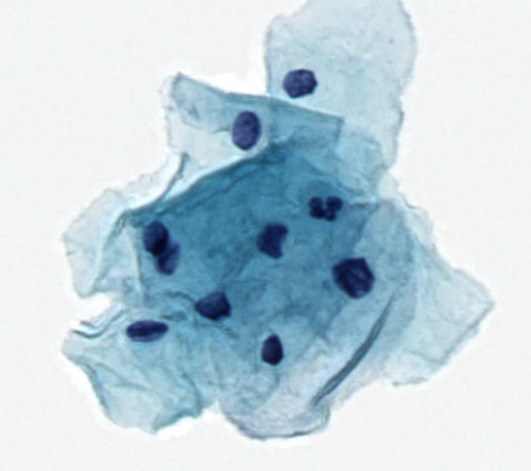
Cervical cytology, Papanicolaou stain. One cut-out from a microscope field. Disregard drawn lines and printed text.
{"finding": "intermediate squamous cell(s)", "category": "normal cellular component"}